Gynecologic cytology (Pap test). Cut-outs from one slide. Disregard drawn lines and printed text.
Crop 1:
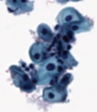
The finding here is ASC-US.
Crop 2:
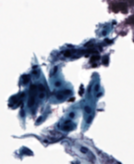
Seen here: squamous metaplasia (category: non-neoplastic finding).
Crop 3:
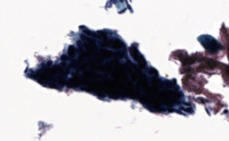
This shows squamous metaplasia.
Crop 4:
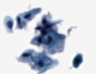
Seen here: squamous metaplasia (category: non-neoplastic finding).
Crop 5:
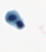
Seen here: squamous metaplasia (category: non-neoplastic finding).